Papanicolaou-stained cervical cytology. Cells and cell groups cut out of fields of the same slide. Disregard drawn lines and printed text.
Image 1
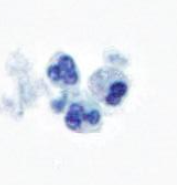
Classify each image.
Neutrophil(s).
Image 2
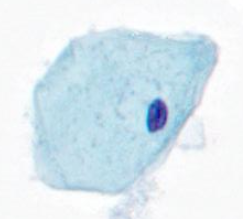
Intermediate squamous cell(s). Category: normal cellular component.
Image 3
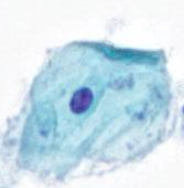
Read as intermediate squamous cell(s).
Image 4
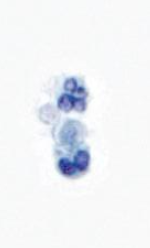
This shows neutrophil(s).
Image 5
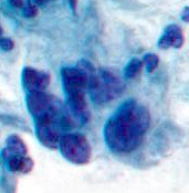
Read as endocervical cell(s).
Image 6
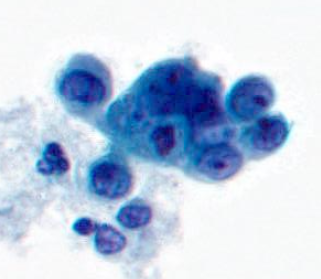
Endocervical cell(s).